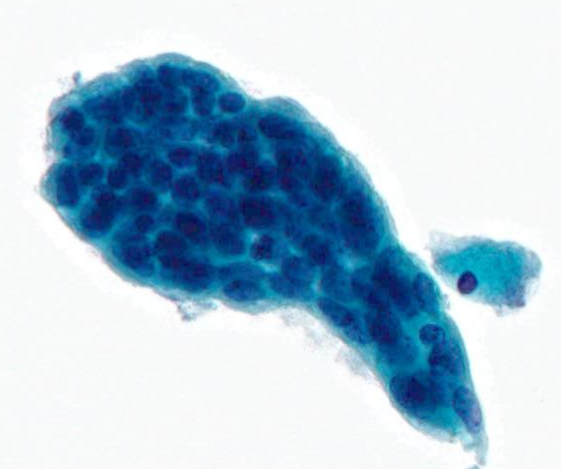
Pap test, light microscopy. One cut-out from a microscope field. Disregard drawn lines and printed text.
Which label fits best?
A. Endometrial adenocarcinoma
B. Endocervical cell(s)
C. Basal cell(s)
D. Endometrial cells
B. Endocervical cell(s)